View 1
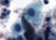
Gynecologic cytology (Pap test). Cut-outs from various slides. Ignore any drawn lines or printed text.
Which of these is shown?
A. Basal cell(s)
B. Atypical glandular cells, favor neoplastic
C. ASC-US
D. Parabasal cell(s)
D. Parabasal cell(s)
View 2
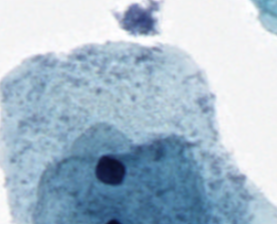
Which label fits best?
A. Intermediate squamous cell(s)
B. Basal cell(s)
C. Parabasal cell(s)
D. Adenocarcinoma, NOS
A. Intermediate squamous cell(s)
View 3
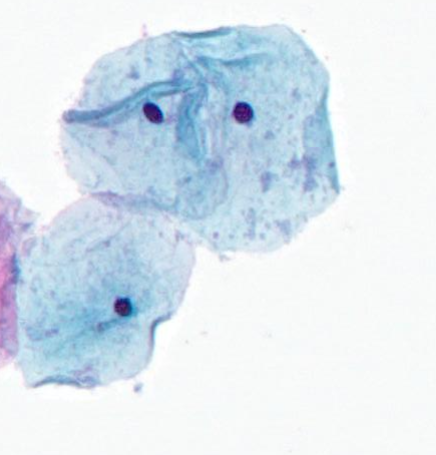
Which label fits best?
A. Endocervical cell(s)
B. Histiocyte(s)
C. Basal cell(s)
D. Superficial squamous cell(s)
D. Superficial squamous cell(s)